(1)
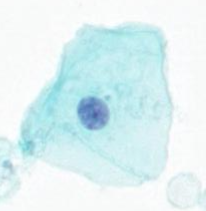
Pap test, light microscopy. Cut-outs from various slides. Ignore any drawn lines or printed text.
Finding: intermediate squamous cell(s)
Category: normal cellular component
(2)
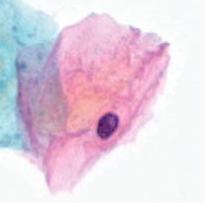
Finding: superficial squamous cell(s)
Category: normal cellular component
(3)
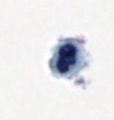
Finding: neutrophil(s)
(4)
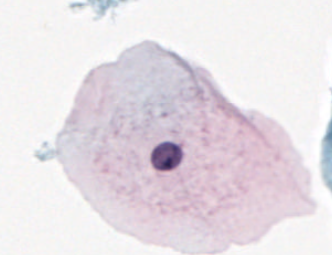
Finding: superficial squamous cell(s)
Category: normal cellular component